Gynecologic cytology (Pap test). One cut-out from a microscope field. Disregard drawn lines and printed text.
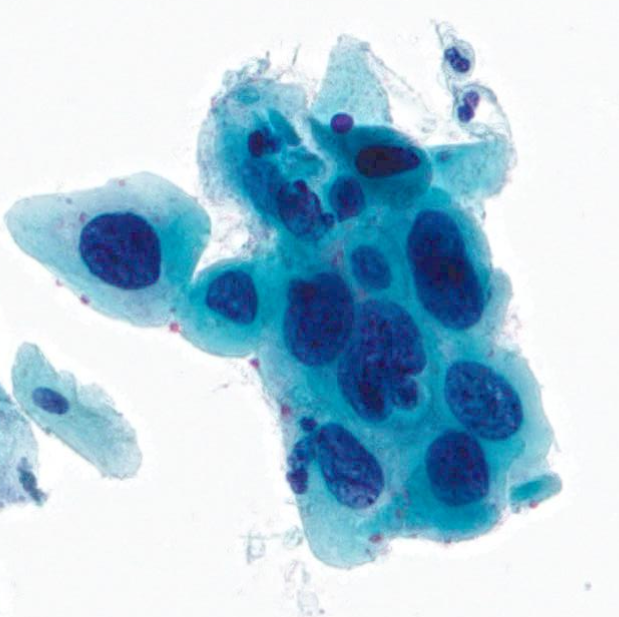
Interpretation: HSIL.